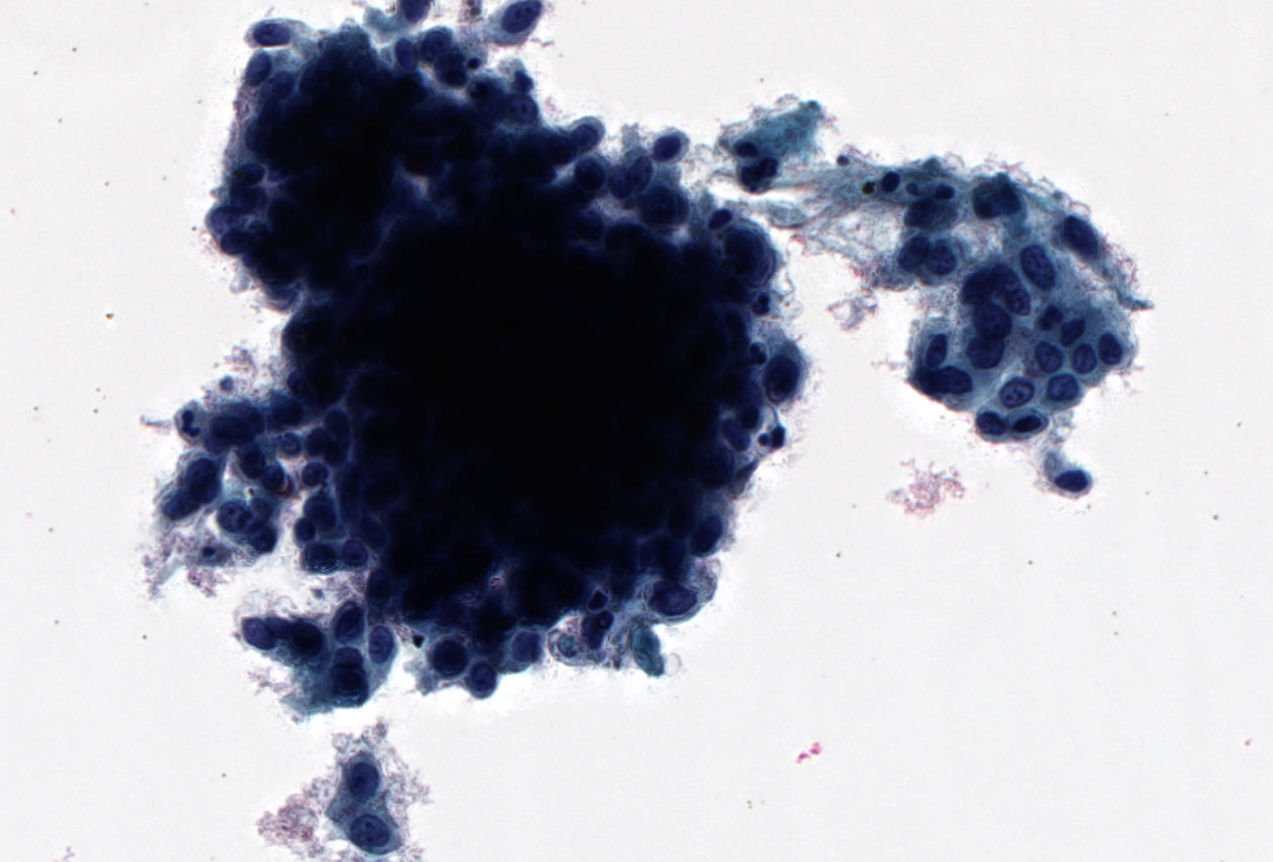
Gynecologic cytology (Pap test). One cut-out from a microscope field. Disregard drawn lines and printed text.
Seen here: atypical squamous cells, cannot exclude HSIL (ASC-H) (category: epithelial cell abnormality, squamous).